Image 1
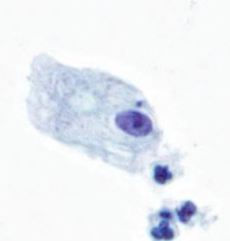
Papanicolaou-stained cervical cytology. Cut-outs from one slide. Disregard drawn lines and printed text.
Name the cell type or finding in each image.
Seen here: intermediate squamous cell(s) (category: normal cellular component).
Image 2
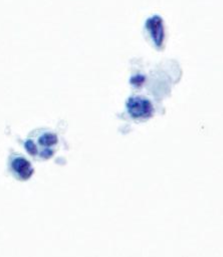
Neutrophil(s).
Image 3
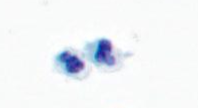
Interpretation: neutrophil(s).
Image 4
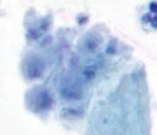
Trichomonas vaginalis. Category: organism.
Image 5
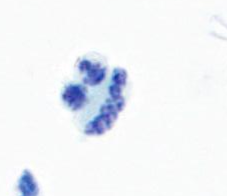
Read as neutrophil(s).